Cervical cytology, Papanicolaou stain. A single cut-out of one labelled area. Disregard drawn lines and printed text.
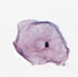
Read as superficial squamous cell(s).